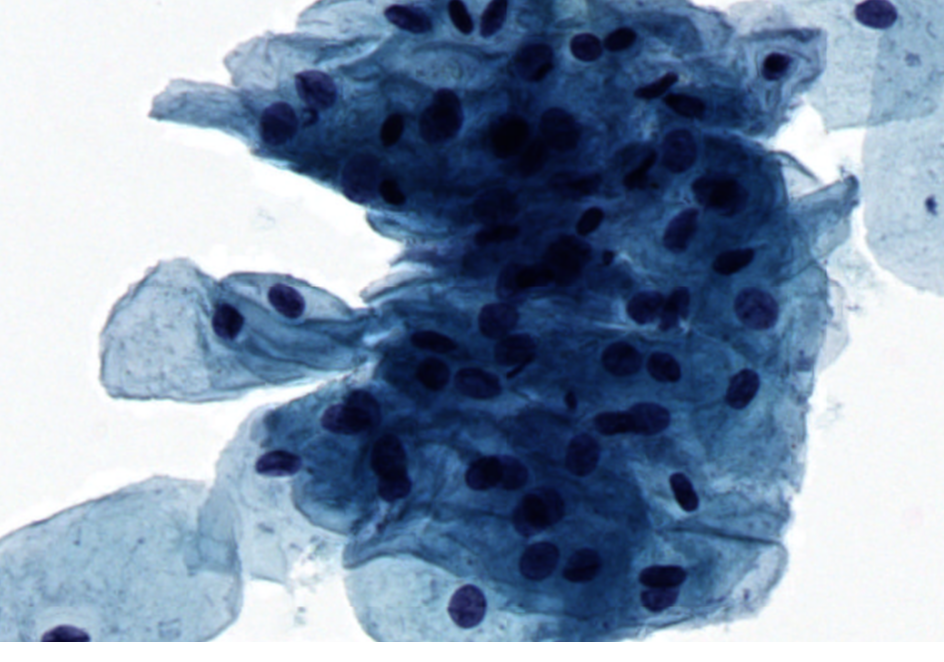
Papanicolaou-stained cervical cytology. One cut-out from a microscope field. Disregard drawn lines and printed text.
Read as intermediate squamous cell(s).